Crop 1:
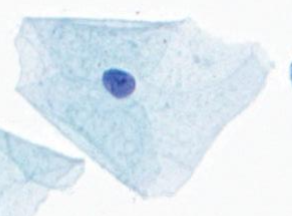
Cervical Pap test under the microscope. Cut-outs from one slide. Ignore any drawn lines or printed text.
The finding here is intermediate squamous cell(s).
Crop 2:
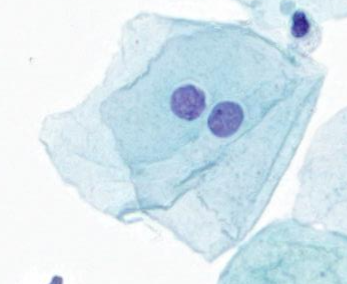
Intermediate squamous cell(s).
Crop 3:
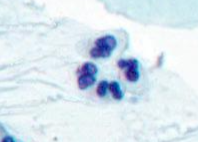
This shows polymorphonuclear neutrophil(s).